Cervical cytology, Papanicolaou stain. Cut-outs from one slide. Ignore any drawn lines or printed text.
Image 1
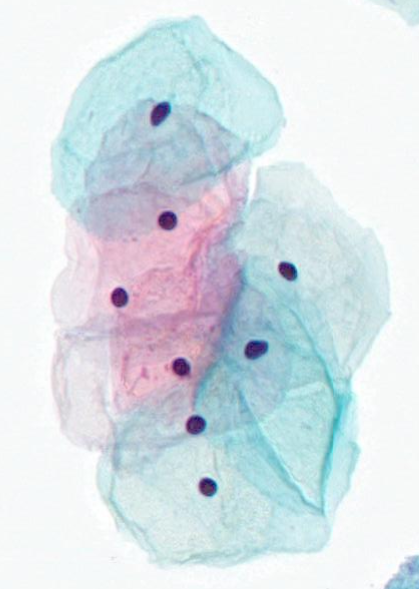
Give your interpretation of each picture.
Superficial squamous cell(s).
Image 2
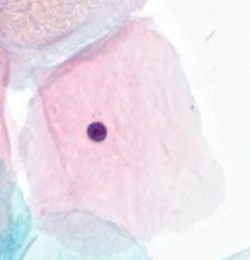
Interpretation: superficial squamous cell(s).
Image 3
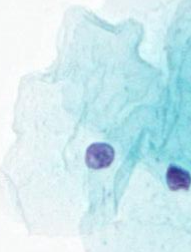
Read as intermediate squamous cell(s).
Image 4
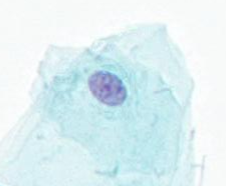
Interpretation: intermediate squamous cell(s).
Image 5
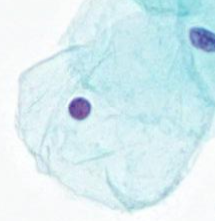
Interpretation: superficial squamous cell(s).
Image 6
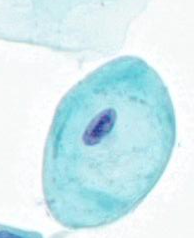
This shows parabasal cell(s).
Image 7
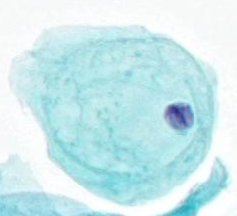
This shows intermediate squamous cell(s).
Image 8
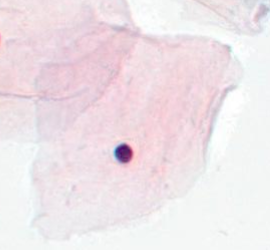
Seen here: superficial squamous cell(s) (category: normal cellular component).